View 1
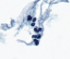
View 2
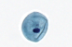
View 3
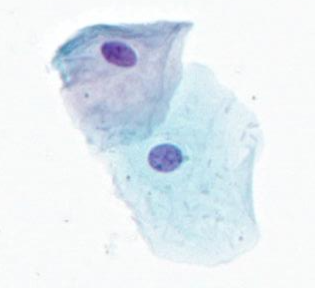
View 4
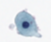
Cervical Pap test under the microscope.
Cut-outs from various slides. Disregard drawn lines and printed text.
View 1: neutrophil(s)
View 2: parabasal cell(s)
View 3: intermediate squamous cell(s)
View 4: squamous metaplasia